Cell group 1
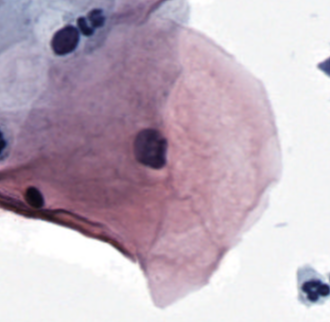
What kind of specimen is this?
Gynecologic cytology (Pap test).
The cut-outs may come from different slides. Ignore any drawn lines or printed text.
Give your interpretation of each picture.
Intermediate squamous cell(s).
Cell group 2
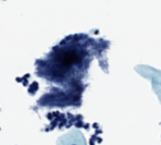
Bacteria morphologically consistent with Actinomyces spp.
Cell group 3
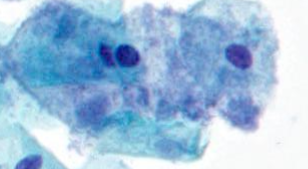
The finding here is Gardnerella vaginalis.
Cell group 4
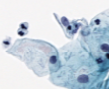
Interpretation: intermediate squamous cell(s).
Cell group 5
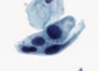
Seen here: atypical squamous cells, cannot exclude HSIL (ASC-H) (category: epithelial cell abnormality, squamous).